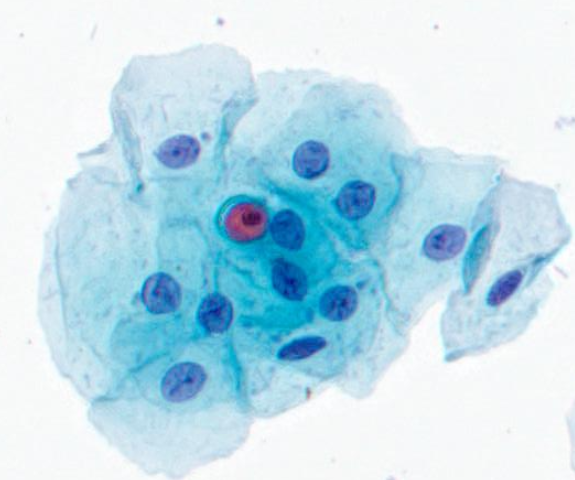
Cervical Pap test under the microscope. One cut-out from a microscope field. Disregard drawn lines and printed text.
Interpretation: intermediate squamous cell(s).